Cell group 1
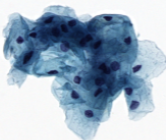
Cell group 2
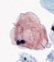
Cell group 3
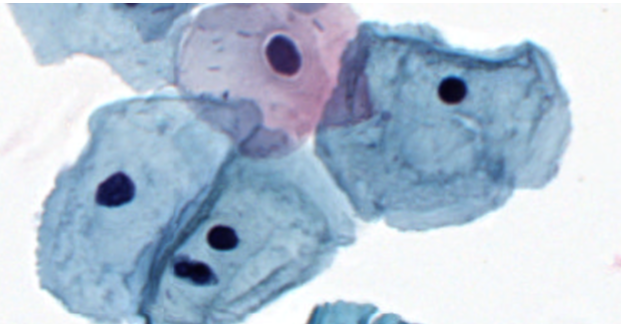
Cervical Pap test under the microscope.
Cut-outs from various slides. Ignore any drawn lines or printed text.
Cell group 1: intermediate squamous cell(s)
Cell group 2: superficial squamous cell(s)
Cell group 3: intermediate squamous cell(s)